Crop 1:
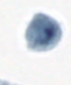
Cervical Pap test under the microscope.
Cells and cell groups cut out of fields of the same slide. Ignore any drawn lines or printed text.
Seen here: Trichomonas vaginalis (category: organism).
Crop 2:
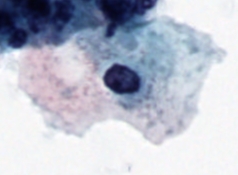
This shows intermediate squamous cell(s).
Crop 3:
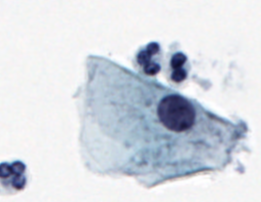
Interpretation: intermediate squamous cell(s).
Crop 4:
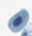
This shows squamous metaplasia.
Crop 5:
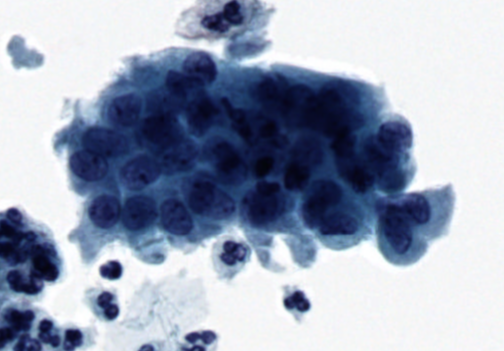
Seen here: endocervical cell(s) (category: normal cellular component).
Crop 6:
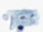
Interpretation: squamous cell(s) with a perinuclear halo.